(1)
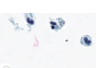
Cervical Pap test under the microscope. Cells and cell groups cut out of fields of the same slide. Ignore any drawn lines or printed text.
Read as polymorphonuclear neutrophil(s).
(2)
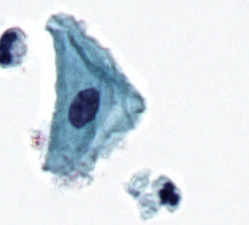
Intermediate squamous cell(s).
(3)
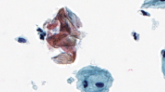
This shows keratotic change.
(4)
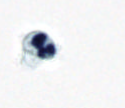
Read as polymorphonuclear neutrophil(s).
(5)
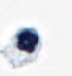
Read as polymorphonuclear neutrophil(s).
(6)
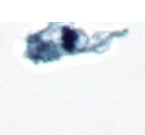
Polymorphonuclear neutrophil(s).